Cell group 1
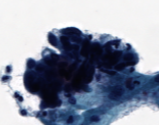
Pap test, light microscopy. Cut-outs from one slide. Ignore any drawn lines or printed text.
Finding: ASC-H
Category: epithelial cell abnormality, squamous
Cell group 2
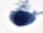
Finding: ASC-H
Category: epithelial cell abnormality, squamous
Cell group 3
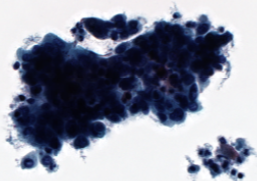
Finding: ASC-H
Category: epithelial cell abnormality, squamous